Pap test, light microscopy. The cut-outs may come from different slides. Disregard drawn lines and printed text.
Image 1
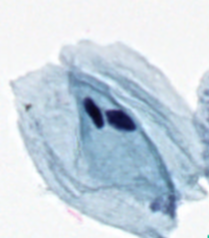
{"finding": "superficial squamous cell(s)", "category": "normal cellular component"}
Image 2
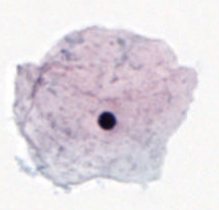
{"finding": "superficial squamous cell(s)", "category": "normal cellular component"}
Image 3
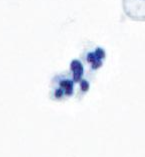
{"finding": "neutrophil(s)"}
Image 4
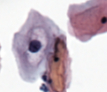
{"finding": "ASC-US", "category": "epithelial cell abnormality, squamous"}